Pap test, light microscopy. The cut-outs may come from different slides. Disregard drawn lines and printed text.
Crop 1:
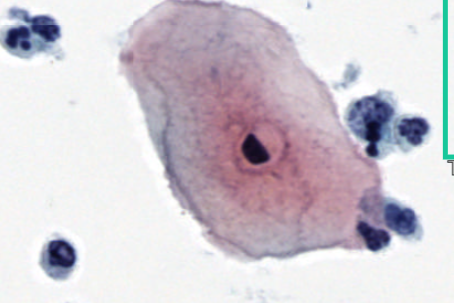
Superficial squamous cell(s).
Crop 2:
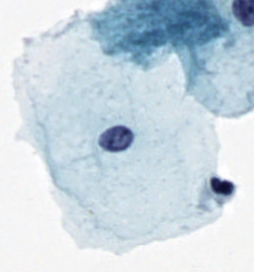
Interpretation: intermediate squamous cell(s).
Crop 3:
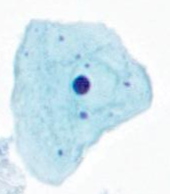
Interpretation: superficial squamous cell(s).
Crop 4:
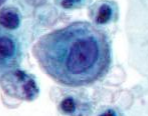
This shows atypical squamous cells of undetermined significance (ASC-US).
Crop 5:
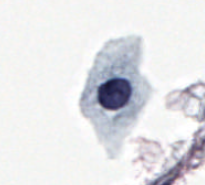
Atypical squamous cells of undetermined significance (ASC-US). Category: epithelial cell abnormality, squamous.
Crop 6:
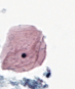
Superficial squamous cell(s).